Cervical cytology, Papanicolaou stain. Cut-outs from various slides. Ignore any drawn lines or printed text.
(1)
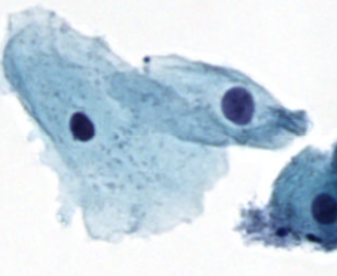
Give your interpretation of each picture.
Seen here: intermediate squamous cell(s) (category: normal cellular component).
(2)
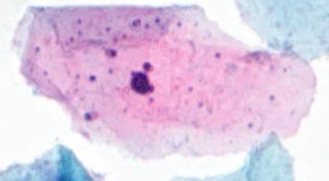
The finding here is superficial squamous cell(s).
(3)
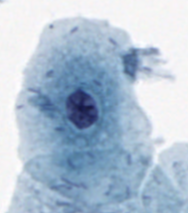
This shows intermediate squamous cell(s).